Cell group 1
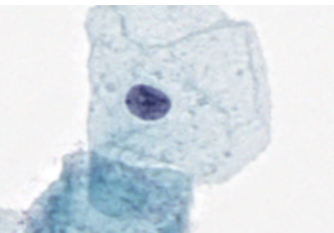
Cervical Pap test under the microscope.
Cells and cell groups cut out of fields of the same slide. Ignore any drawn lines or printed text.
Read as intermediate squamous cell(s).
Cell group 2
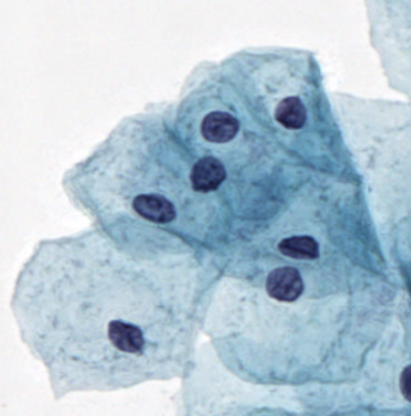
Seen here: intermediate squamous cell(s) (category: normal cellular component).
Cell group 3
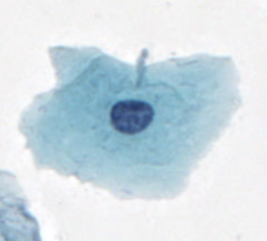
Intermediate squamous cell(s). Category: normal cellular component.
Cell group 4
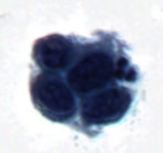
The finding here is endocervical glandular cell(s).